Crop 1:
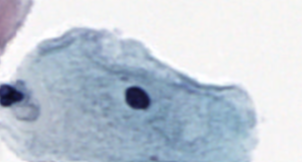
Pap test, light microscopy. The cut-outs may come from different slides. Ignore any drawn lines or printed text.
Finding: superficial squamous cell(s)
Category: normal cellular component
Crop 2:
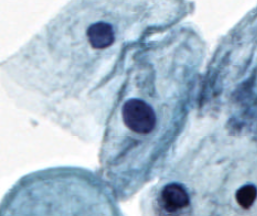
Finding: intermediate squamous cell(s)
Category: normal cellular component
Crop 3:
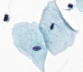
Finding: intermediate squamous cell(s)
Category: normal cellular component
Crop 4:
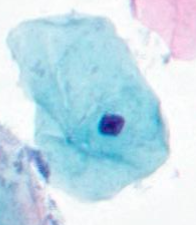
Finding: intermediate squamous cell(s)
Category: normal cellular component
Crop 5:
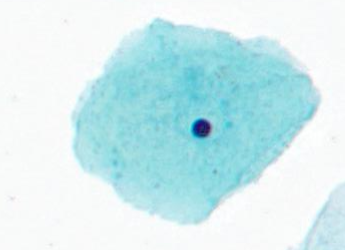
Finding: superficial squamous cell(s)
Category: normal cellular component
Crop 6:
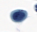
Finding: squamous metaplasia
Category: non-neoplastic finding
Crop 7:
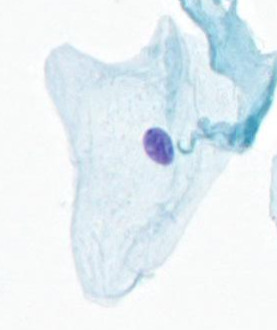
Finding: intermediate squamous cell(s)
Category: normal cellular component
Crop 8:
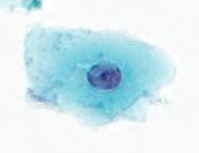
Finding: intermediate squamous cell(s)
Category: normal cellular component